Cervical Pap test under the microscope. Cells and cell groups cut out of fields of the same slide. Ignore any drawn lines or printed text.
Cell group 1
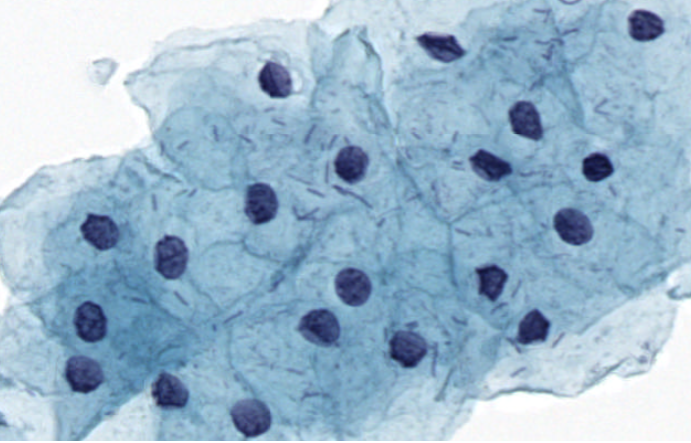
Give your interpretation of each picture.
Read as intermediate squamous cell(s).
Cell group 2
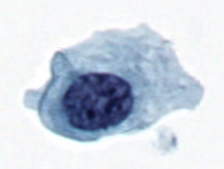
Interpretation: low-grade squamous intraepithelial lesion (LSIL).
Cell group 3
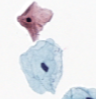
Read as superficial squamous cell(s).